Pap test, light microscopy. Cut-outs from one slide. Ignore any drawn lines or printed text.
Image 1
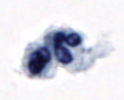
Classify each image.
This shows polymorphonuclear neutrophil(s).
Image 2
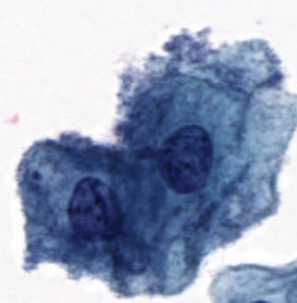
This shows atypical squamous cells of undetermined significance (ASC-US).
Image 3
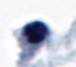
Interpretation: polymorphonuclear neutrophil(s).
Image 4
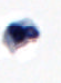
This shows polymorphonuclear neutrophil(s).
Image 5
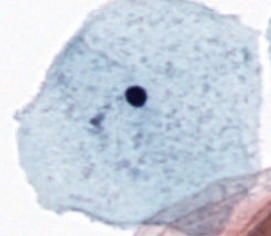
Seen here: superficial squamous cell(s) (category: normal cellular component).
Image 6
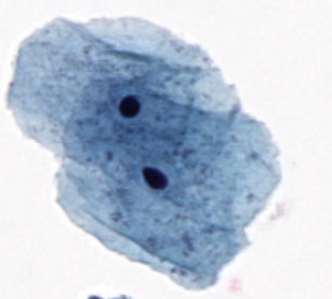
Read as superficial squamous cell(s).
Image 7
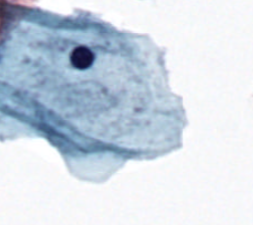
This shows superficial squamous cell(s).
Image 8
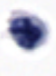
This shows polymorphonuclear neutrophil(s).